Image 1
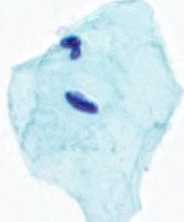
Pap test, light microscopy.
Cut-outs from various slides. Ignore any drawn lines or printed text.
Finding: superficial squamous cell(s)
Category: normal cellular component
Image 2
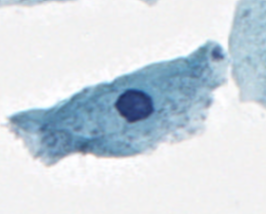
Finding: intermediate squamous cell(s)
Category: normal cellular component